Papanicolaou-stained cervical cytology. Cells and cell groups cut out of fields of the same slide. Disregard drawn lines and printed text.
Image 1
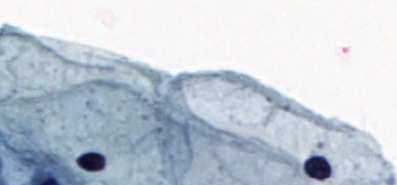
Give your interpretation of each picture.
The finding here is superficial squamous cell(s).
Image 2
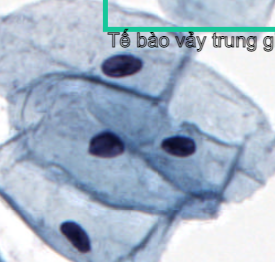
Interpretation: intermediate squamous cell(s).
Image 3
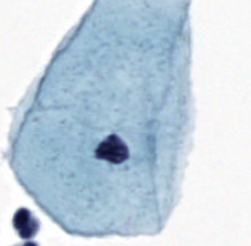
This shows intermediate squamous cell(s).
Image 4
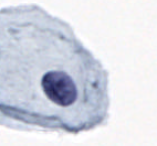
Read as intermediate squamous cell(s).
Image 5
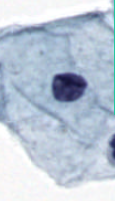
Intermediate squamous cell(s). Category: normal cellular component.
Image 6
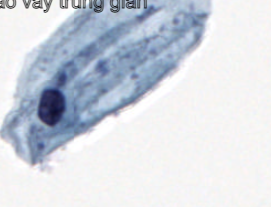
Interpretation: intermediate squamous cell(s).
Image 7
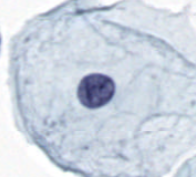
Intermediate squamous cell(s). Category: normal cellular component.
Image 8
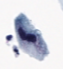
The finding here is low-grade squamous intraepithelial lesion (LSIL).